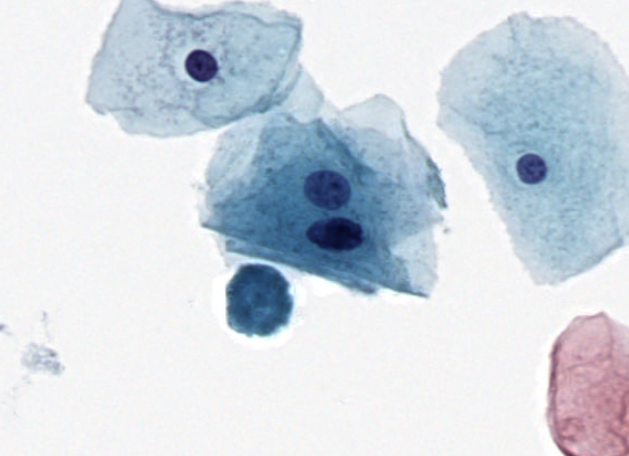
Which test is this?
Papanicolaou-stained cervical cytology.
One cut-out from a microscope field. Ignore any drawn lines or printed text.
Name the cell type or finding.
Gardnerella vaginalis.